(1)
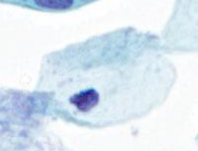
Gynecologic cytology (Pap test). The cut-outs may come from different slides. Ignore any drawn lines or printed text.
Finding: atypical squamous cells of undetermined significance (ASC-US)
Category: epithelial cell abnormality, squamous
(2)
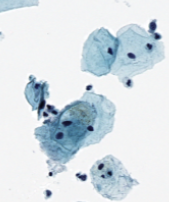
Finding: intermediate squamous cell(s)
Category: normal cellular component
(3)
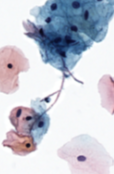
Finding: fungal organisms morphologically consistent with Candida spp.
Category: organism